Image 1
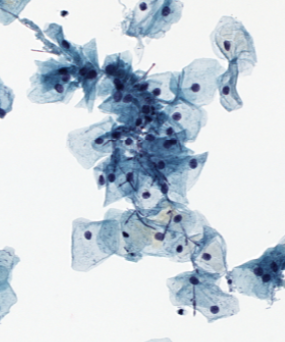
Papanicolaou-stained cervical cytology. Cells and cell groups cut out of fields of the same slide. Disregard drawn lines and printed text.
This shows Candida spp.
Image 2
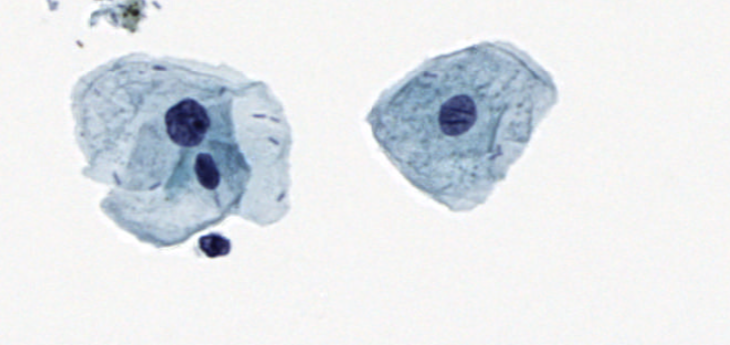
Intermediate squamous cell(s). Category: normal cellular component.
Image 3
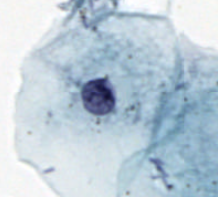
Seen here: intermediate squamous cell(s) (category: normal cellular component).
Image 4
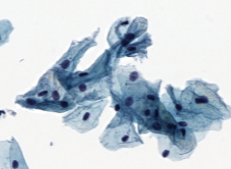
This shows intermediate squamous cell(s).
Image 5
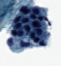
Interpretation: endocervical cell(s).
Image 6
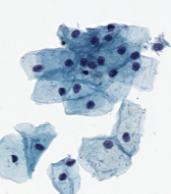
Interpretation: intermediate squamous cell(s).
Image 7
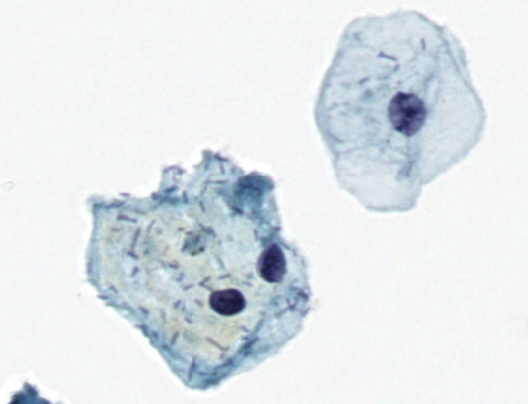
Intermediate squamous cell(s). Category: normal cellular component.
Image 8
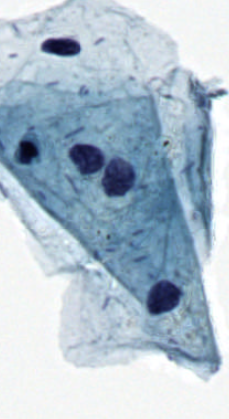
The finding here is intermediate squamous cell(s).